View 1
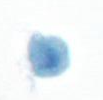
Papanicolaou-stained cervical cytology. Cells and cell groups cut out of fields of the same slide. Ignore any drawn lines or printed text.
Finding: Trichomonas vaginalis
Category: organism
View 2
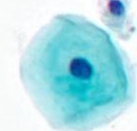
Finding: intermediate squamous cell(s)
Category: normal cellular component
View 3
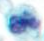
Finding: neutrophil(s)
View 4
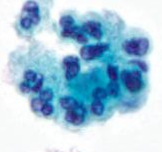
Finding: neutrophil(s)
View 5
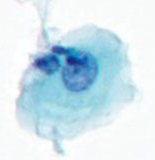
Finding: intermediate squamous cell(s)
Category: normal cellular component
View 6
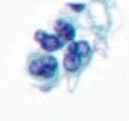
Finding: neutrophil(s)